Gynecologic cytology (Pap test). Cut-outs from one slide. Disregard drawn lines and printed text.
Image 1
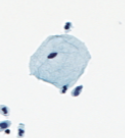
Interpretation: superficial squamous cell(s).
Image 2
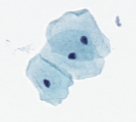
This shows intermediate squamous cell(s).
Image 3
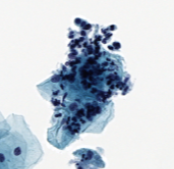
The finding here is neutrophil(s).
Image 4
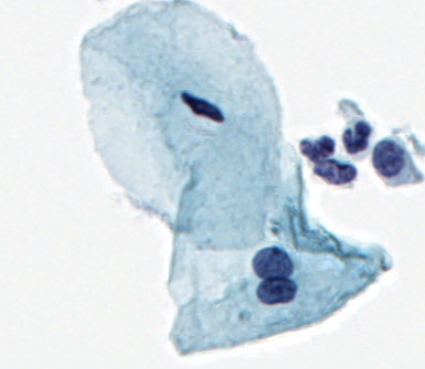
Interpretation: intermediate squamous cell(s).
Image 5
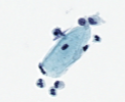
Intermediate squamous cell(s). Category: normal cellular component.